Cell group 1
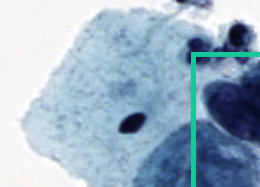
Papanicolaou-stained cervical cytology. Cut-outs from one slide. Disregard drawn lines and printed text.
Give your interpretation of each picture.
Superficial squamous cell(s). Category: normal cellular component.
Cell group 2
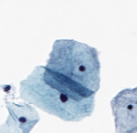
Interpretation: Gardnerella vaginalis (shift in flora suggestive of bacterial vaginosis).
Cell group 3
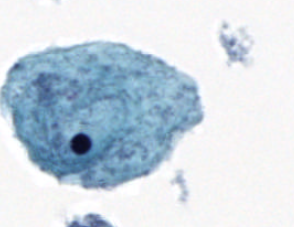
Seen here: Gardnerella vaginalis (shift in flora suggestive of bacterial vaginosis) (category: organism).
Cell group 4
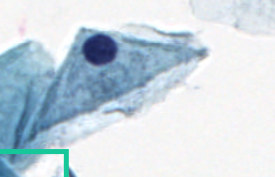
Read as intermediate squamous cell(s).
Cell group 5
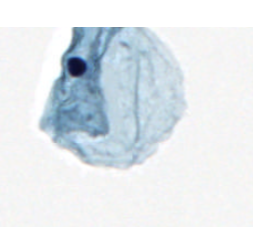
Superficial squamous cell(s). Category: normal cellular component.
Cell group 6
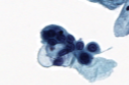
The finding here is ASC-H.